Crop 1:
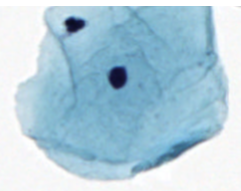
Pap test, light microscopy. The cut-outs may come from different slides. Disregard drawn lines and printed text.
{"finding": "superficial squamous cell(s)", "category": "normal cellular component"}
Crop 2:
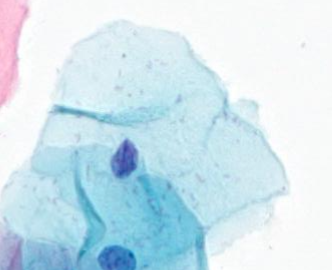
{"finding": "intermediate squamous cell(s)", "category": "normal cellular component"}
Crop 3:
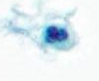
{"finding": "neutrophil(s)"}